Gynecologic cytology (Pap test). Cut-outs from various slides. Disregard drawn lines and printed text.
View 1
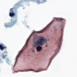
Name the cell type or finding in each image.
Superficial squamous cell(s).
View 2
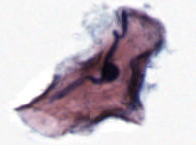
This shows superficial squamous cell(s).
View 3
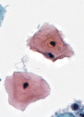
The finding here is superficial squamous cell(s).
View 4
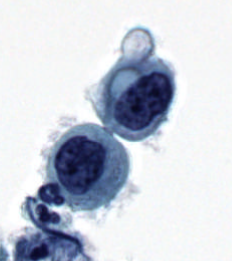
The finding here is HSIL.
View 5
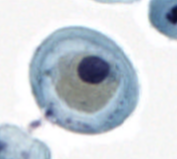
Parabasal cell(s).